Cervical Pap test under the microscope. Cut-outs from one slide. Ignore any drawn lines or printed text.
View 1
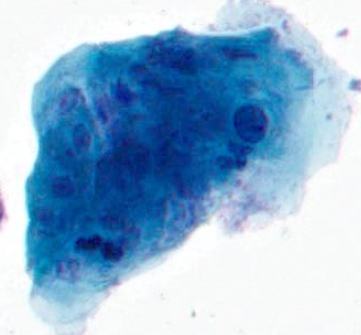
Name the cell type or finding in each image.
The finding here is Trichomonas vaginalis.
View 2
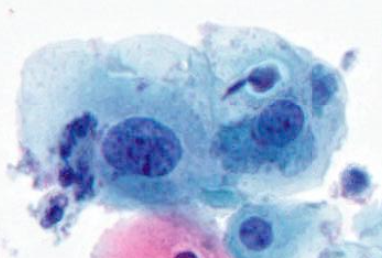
Seen here: LSIL (category: epithelial cell abnormality, squamous).
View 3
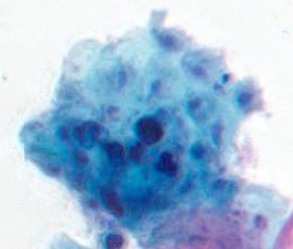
Interpretation: Trichomonas vaginalis.